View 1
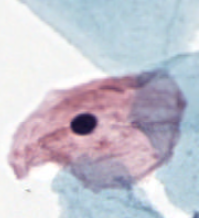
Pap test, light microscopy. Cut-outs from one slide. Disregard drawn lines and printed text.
Finding: superficial squamous cell(s)
Category: normal cellular component
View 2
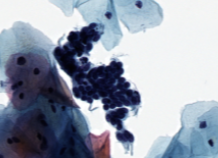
Finding: endocervical cell(s)
Category: normal cellular component